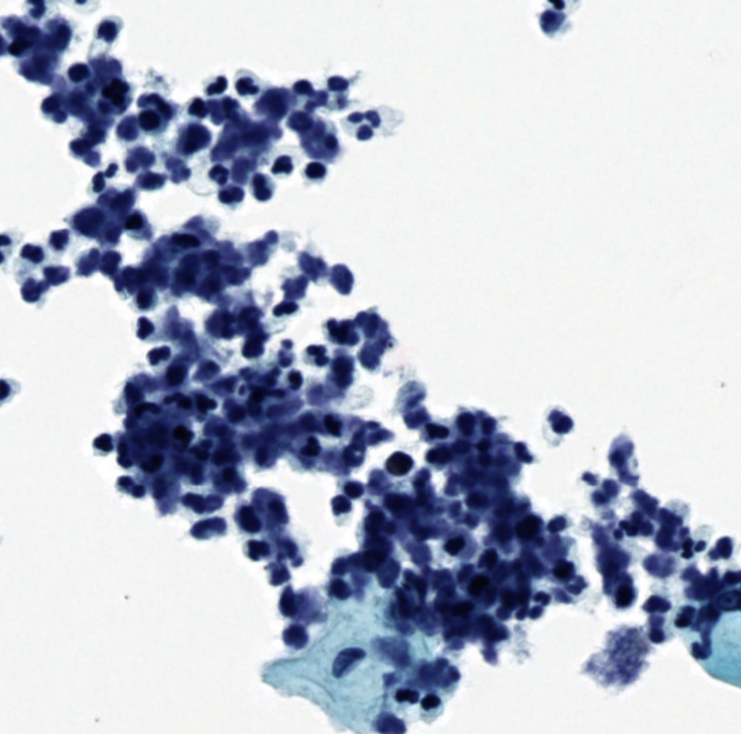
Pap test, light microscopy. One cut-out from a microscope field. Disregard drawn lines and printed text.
{"finding": "neutrophil(s)"}